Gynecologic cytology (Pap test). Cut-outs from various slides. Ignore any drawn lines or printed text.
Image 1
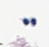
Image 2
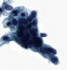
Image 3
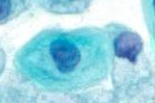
Image 1: lymphocyte(s)
Image 2: endocervical glandular cell(s)
Image 3: squamous metaplasia